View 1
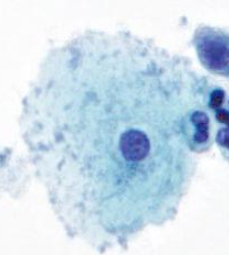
Cervical Pap test under the microscope.
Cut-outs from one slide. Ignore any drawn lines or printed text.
Seen here: intermediate squamous cell(s) (category: normal cellular component).
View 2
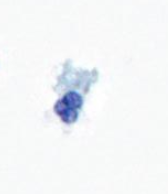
Read as neutrophil(s).
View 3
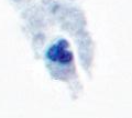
The finding here is neutrophil(s).
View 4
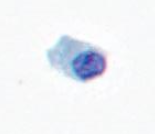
Interpretation: endocervical cell(s).
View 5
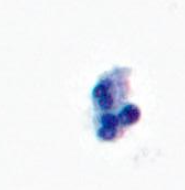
Read as neutrophil(s).
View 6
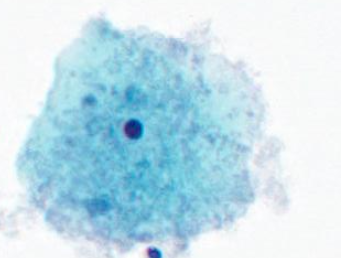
Seen here: superficial squamous cell(s) (category: normal cellular component).